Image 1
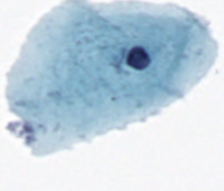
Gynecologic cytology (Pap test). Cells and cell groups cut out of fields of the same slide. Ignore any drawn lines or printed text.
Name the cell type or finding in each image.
Superficial squamous cell(s). Category: normal cellular component.
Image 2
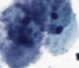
The finding here is Gardnerella vaginalis (shift in flora suggestive of bacterial vaginosis).
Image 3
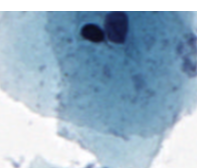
This shows superficial squamous cell(s).